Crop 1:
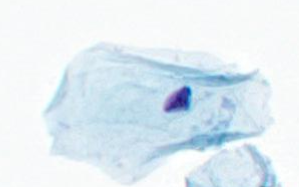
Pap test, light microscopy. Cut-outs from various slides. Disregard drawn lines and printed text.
Seen here: atypical squamous cells of undetermined significance (ASC-US) (category: epithelial cell abnormality, squamous).
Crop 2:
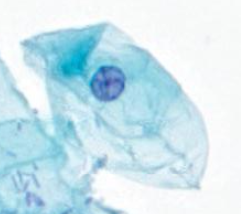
The finding here is intermediate squamous cell(s).
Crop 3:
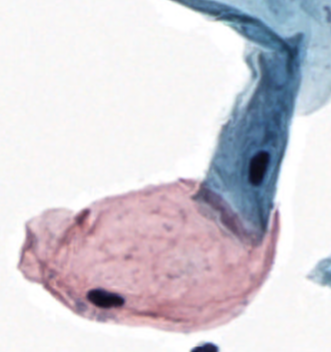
The finding here is superficial squamous cell(s).
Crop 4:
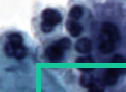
Seen here: HSIL (category: epithelial cell abnormality, squamous).
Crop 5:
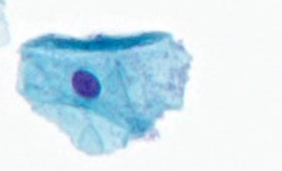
The finding here is intermediate squamous cell(s).